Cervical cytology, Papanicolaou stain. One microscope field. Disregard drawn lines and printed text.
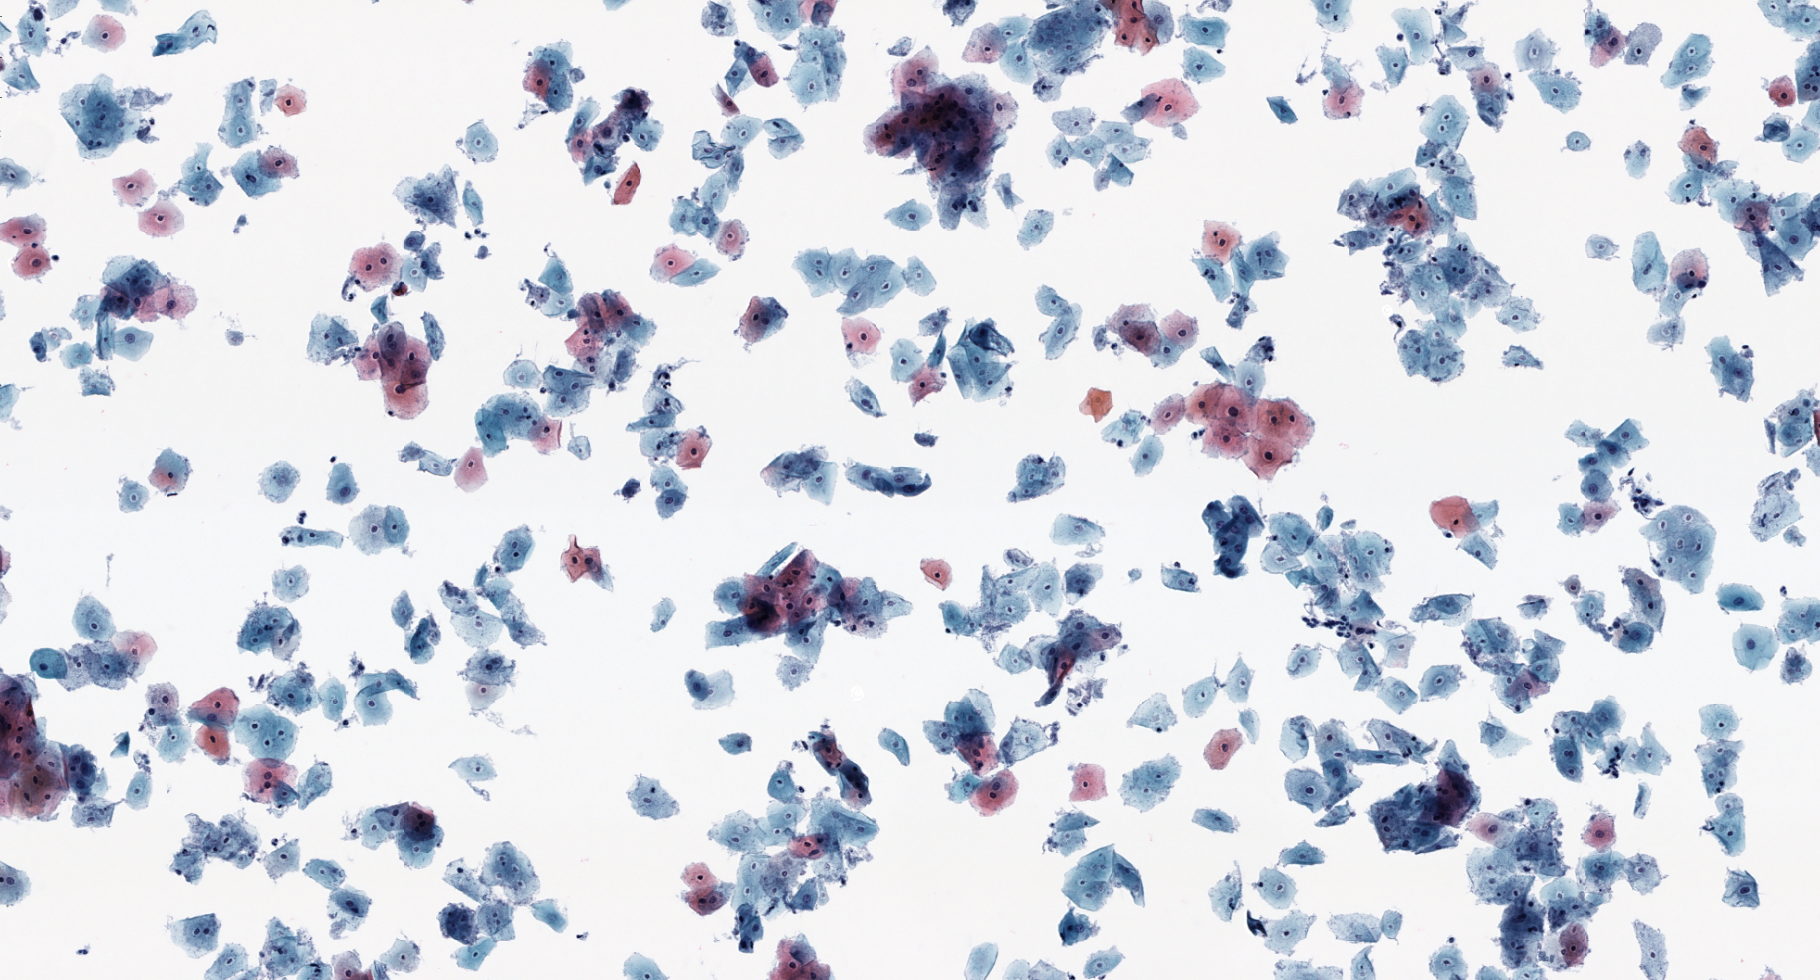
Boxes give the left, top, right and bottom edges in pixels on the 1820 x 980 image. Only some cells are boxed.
Squamous cell(s) with a perinuclear halo at left=248, top=541, right=339, bottom=619
Squamous cell(s) with a perinuclear halo at left=431, top=90, right=541, bottom=192
Squamous cell(s) with a perinuclear halo at left=490, top=344, right=554, bottom=401
Squamous cell(s) with a perinuclear halo at left=791, top=207, right=938, bottom=344
Squamous cell(s) with a perinuclear halo at left=1261, top=625, right=1342, bottom=696